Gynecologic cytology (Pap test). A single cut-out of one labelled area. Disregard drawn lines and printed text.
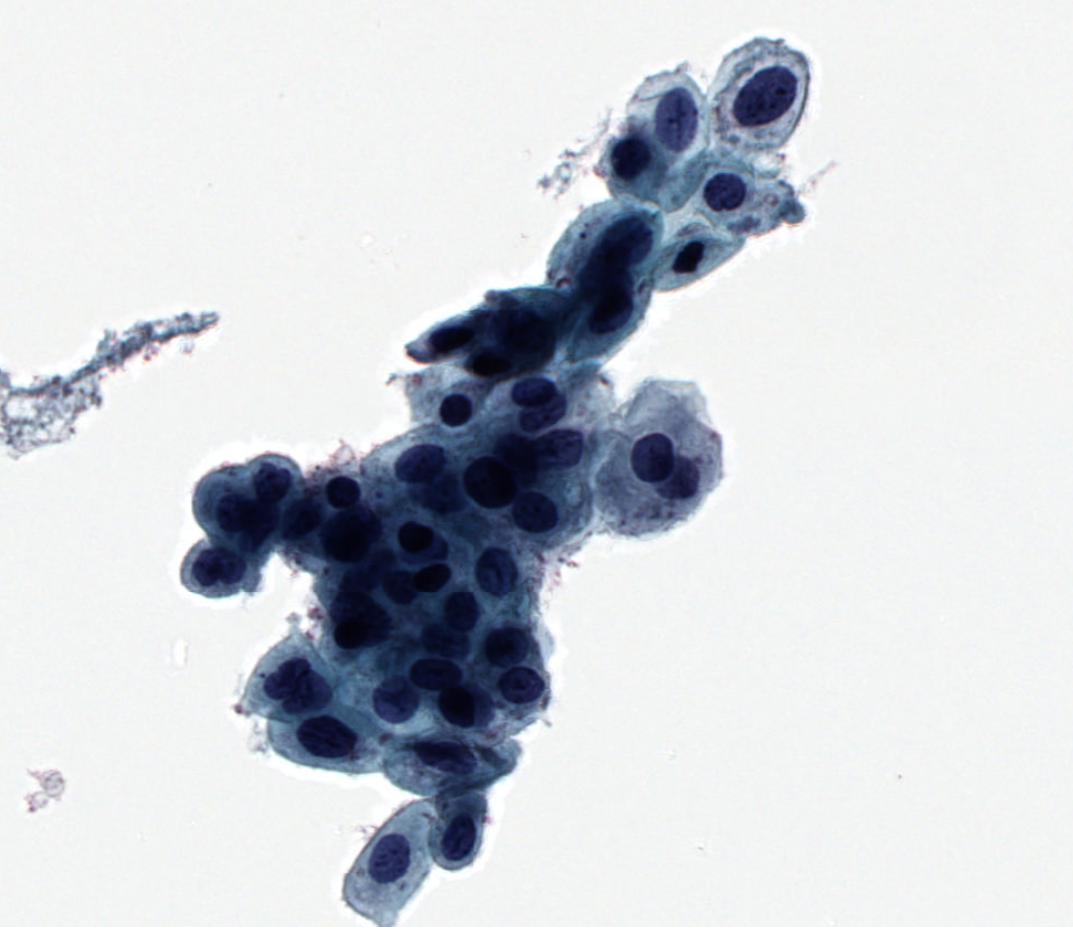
Read as atypical squamous cells, cannot exclude HSIL (ASC-H).